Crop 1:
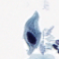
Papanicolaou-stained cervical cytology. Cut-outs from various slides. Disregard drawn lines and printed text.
Finding: ASC-H
Category: epithelial cell abnormality, squamous
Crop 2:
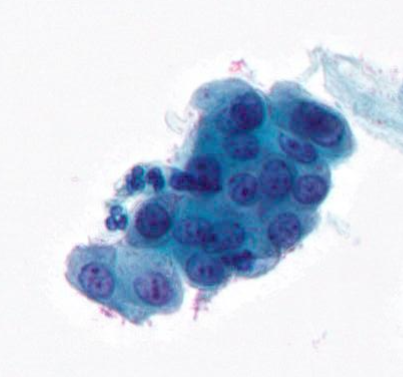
Finding: squamous metaplasia
Category: non-neoplastic finding
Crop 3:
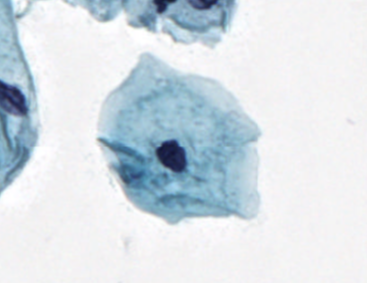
Finding: intermediate squamous cell(s)
Category: normal cellular component